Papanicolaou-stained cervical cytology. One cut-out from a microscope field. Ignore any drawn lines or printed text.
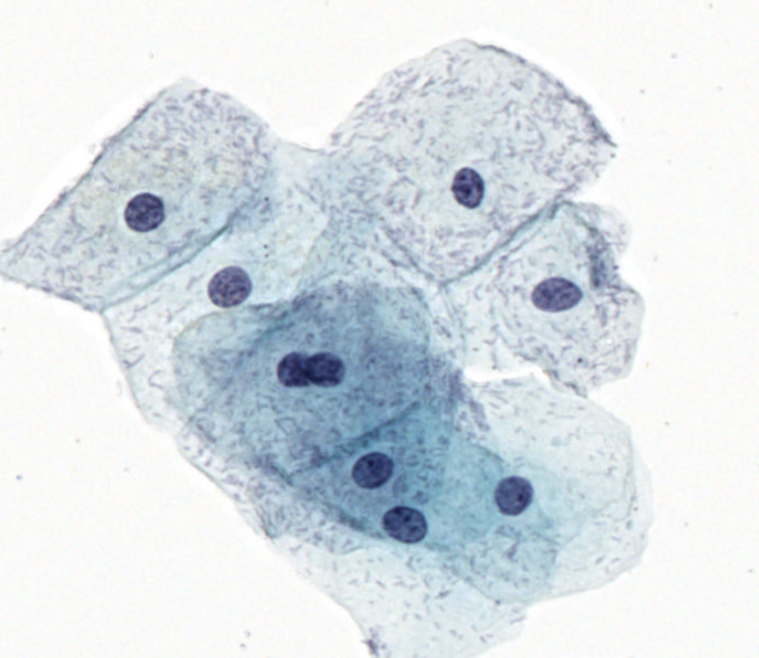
Intermediate squamous cell(s). Category: normal cellular component.